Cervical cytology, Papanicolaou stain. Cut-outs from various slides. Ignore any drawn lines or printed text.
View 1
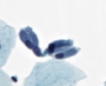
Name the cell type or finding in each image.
Endocervical cell(s).
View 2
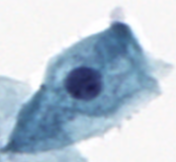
Read as intermediate squamous cell(s).
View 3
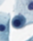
Read as parabasal cell(s).
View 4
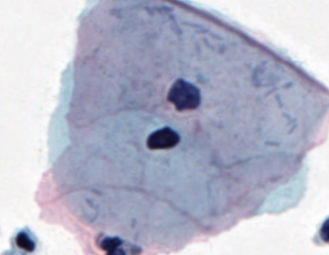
This shows superficial squamous cell(s).
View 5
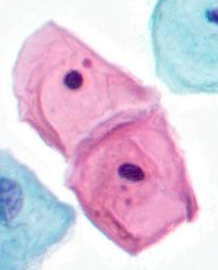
Superficial squamous cell(s).